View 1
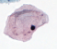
Cervical cytology, Papanicolaou stain.
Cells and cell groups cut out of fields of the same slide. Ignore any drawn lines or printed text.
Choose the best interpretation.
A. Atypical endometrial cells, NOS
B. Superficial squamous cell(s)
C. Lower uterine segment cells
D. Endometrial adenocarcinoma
B. Superficial squamous cell(s)
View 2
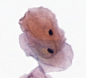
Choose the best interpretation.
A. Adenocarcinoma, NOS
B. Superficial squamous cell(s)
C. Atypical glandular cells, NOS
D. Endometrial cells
B. Superficial squamous cell(s)
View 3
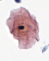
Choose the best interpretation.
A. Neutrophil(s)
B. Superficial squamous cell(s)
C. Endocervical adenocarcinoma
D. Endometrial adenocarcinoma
B. Superficial squamous cell(s)